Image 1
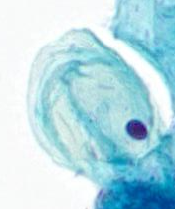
Cervical cytology, Papanicolaou stain.
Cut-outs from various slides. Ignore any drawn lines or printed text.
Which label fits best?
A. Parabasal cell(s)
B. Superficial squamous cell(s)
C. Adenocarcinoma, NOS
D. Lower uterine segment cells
B. Superficial squamous cell(s)
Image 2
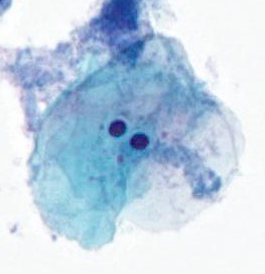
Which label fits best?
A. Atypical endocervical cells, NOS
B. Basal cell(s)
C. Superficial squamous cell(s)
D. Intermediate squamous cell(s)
C. Superficial squamous cell(s)